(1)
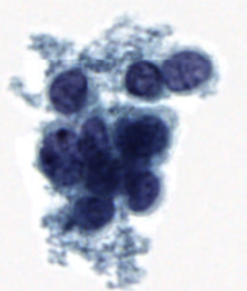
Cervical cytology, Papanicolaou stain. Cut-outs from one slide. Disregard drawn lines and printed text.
{"finding": "HSIL", "category": "epithelial cell abnormality, squamous"}
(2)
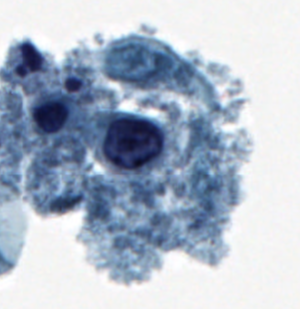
{"finding": "LSIL", "category": "epithelial cell abnormality, squamous"}
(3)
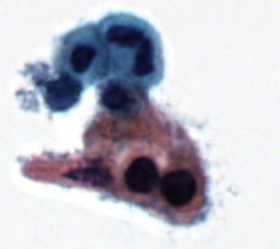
{"finding": "LSIL", "category": "epithelial cell abnormality, squamous"}
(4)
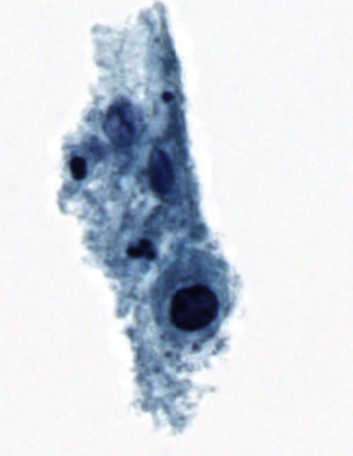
{"finding": "ASC-H", "category": "epithelial cell abnormality, squamous"}
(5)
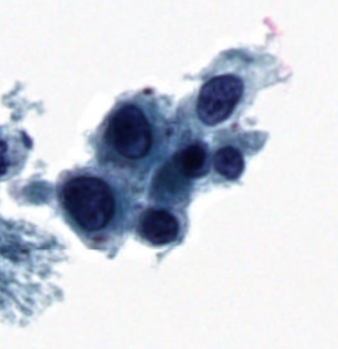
{"finding": "HSIL", "category": "epithelial cell abnormality, squamous"}